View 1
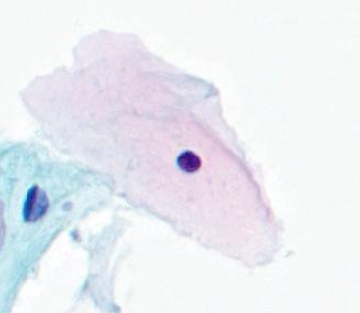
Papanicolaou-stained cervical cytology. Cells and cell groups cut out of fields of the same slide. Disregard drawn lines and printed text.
Interpretation: superficial squamous cell(s).
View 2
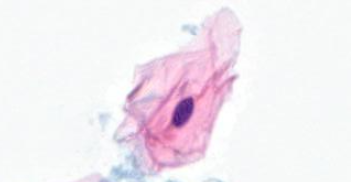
Interpretation: ASC-US.
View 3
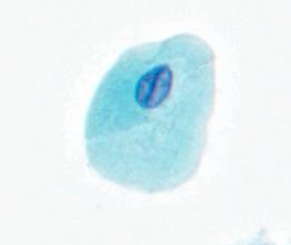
Squamous metaplasia. Category: non-neoplastic finding.
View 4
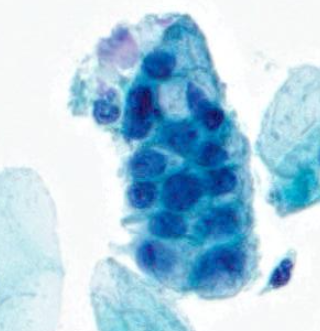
The finding here is endocervical cell(s).
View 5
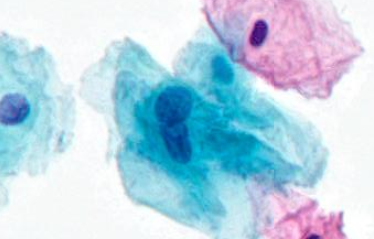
Seen here: low-grade squamous intraepithelial lesion (LSIL) (category: epithelial cell abnormality, squamous).
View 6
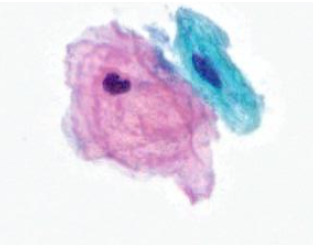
Seen here: superficial squamous cell(s) (category: normal cellular component).
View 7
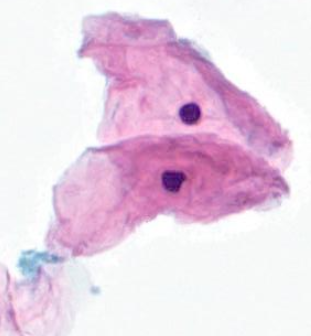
The finding here is superficial squamous cell(s).
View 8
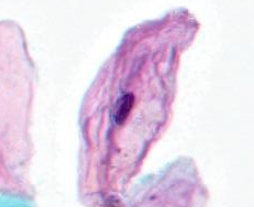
The finding here is superficial squamous cell(s).